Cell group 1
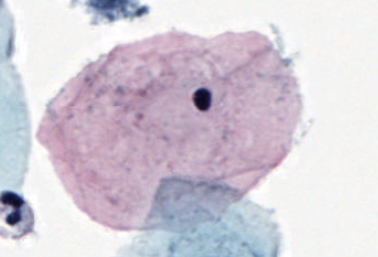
Cervical Pap test under the microscope.
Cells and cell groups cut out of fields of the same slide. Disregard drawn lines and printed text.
{"finding": "superficial squamous cell(s)", "category": "normal cellular component"}
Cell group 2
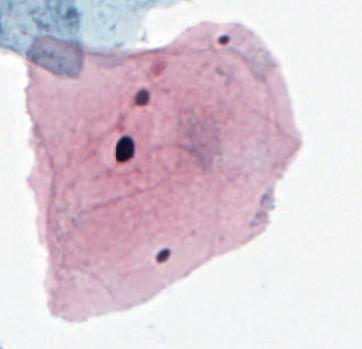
{"finding": "superficial squamous cell(s)", "category": "normal cellular component"}
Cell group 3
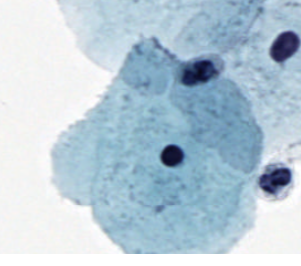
{"finding": "superficial squamous cell(s)", "category": "normal cellular component"}
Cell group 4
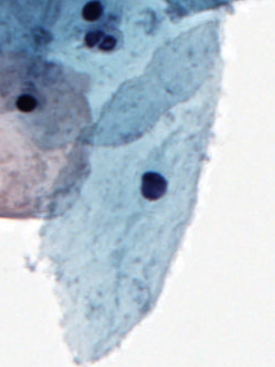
{"finding": "superficial squamous cell(s)", "category": "normal cellular component"}